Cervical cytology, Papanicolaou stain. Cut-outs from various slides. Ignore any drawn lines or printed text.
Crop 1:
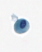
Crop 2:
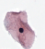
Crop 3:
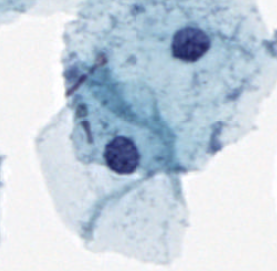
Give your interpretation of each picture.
Crop 1: parabasal cell(s)
Crop 2: superficial squamous cell(s)
Crop 3: Candida spp.